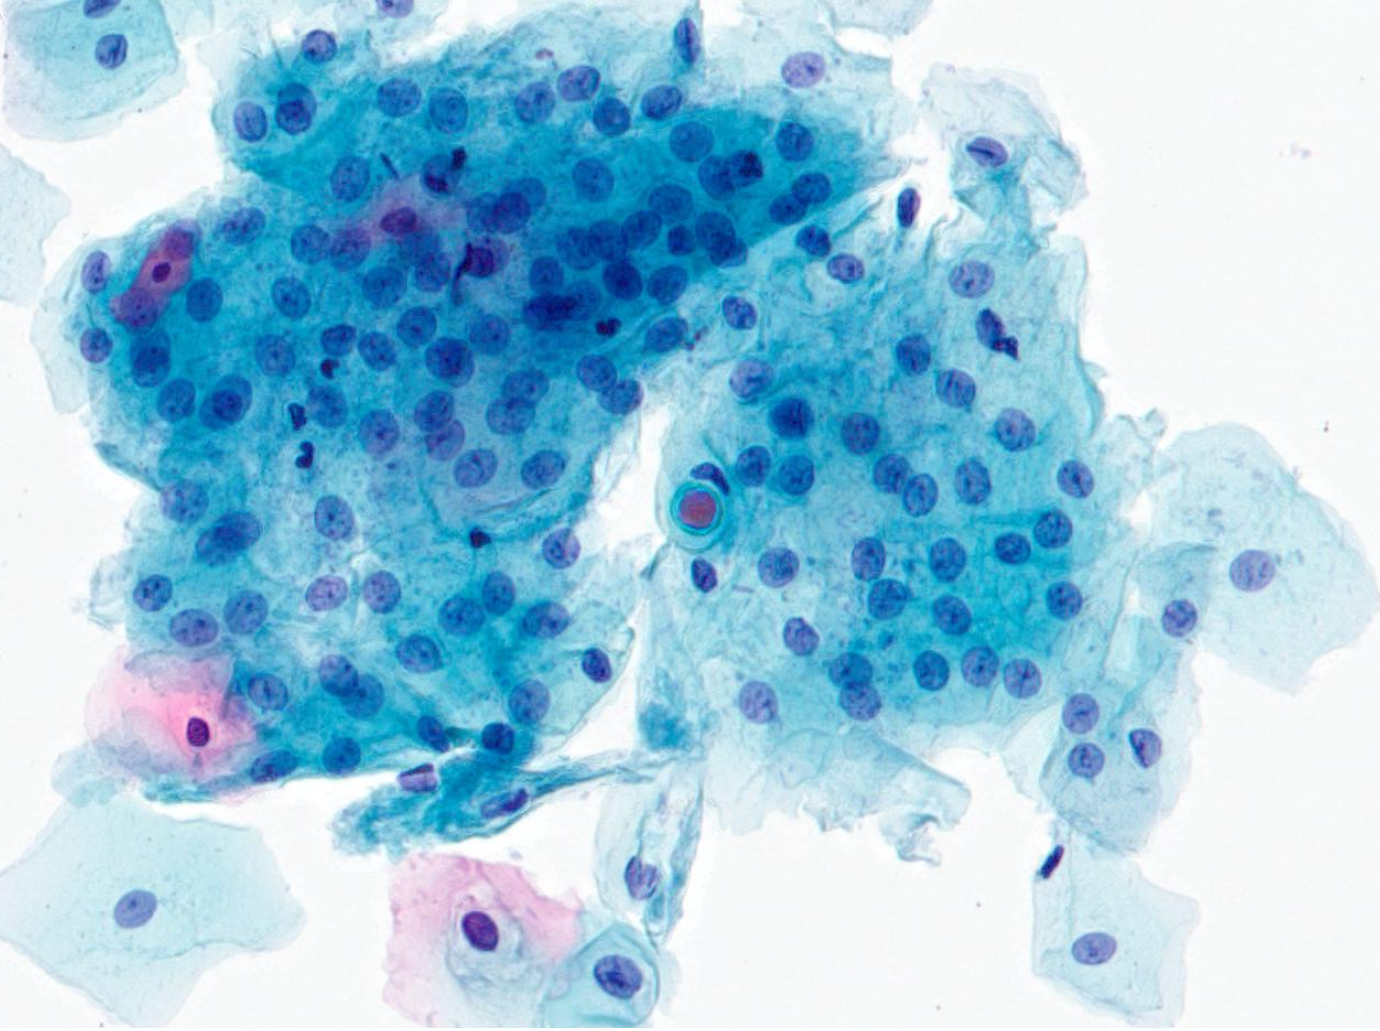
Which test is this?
Pap test, light microscopy.
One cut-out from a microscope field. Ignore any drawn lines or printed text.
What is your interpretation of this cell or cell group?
Read as intermediate squamous cell(s).